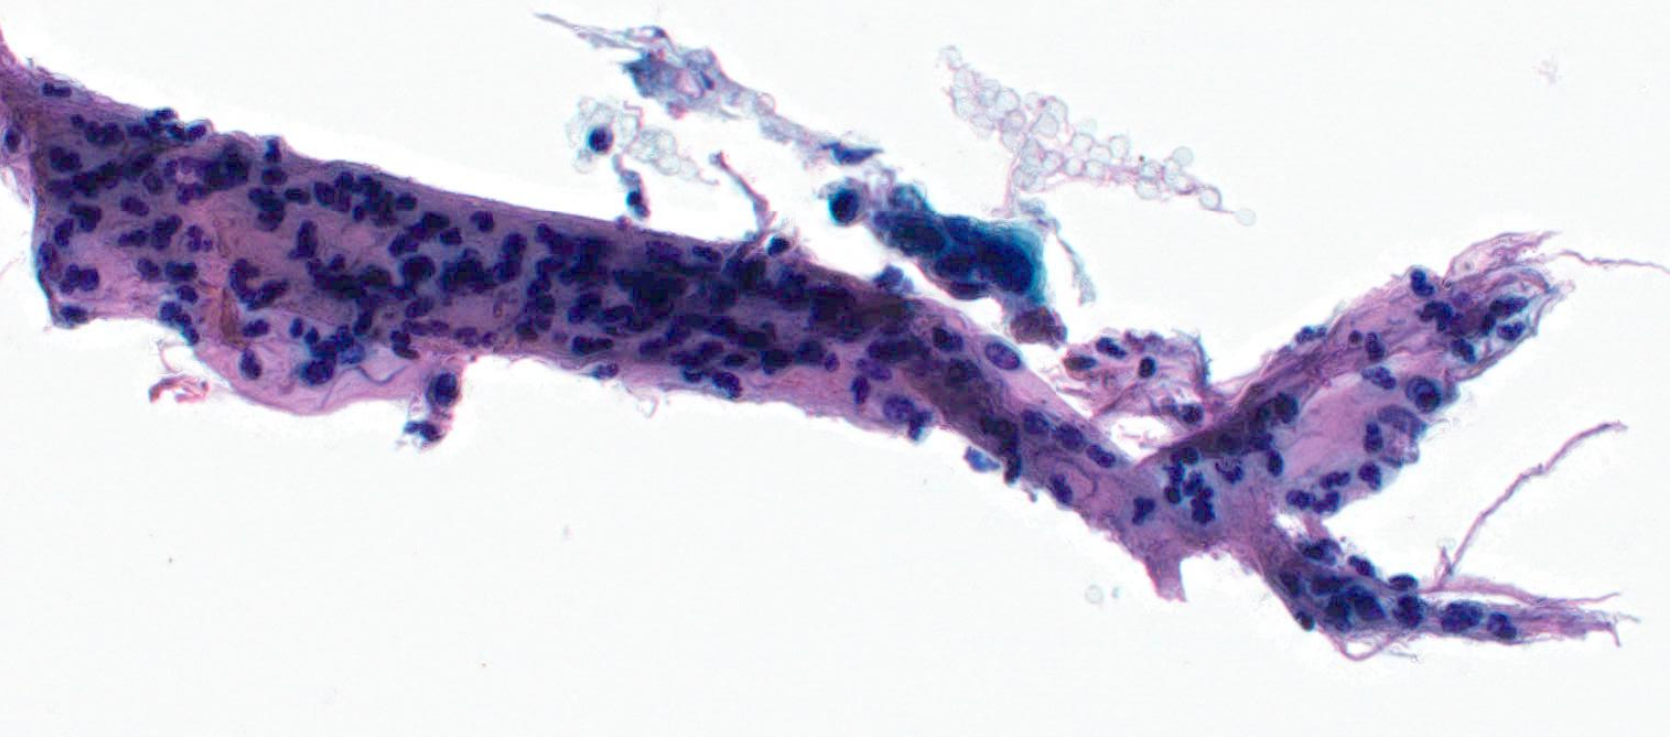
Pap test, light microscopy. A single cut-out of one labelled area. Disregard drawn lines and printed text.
Interpretation: neutrophil(s).